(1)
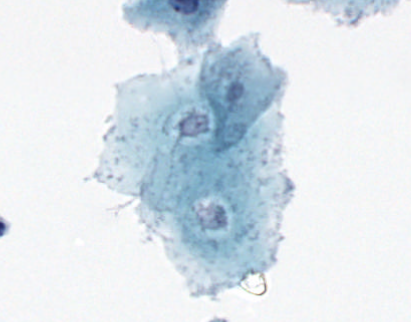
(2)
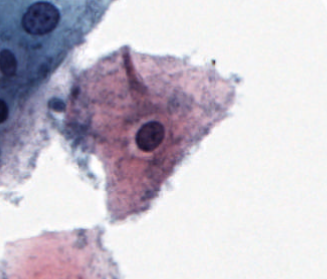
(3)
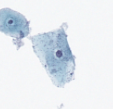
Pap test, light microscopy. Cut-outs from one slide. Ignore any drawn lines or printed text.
Image 1: squamous cell(s) with a perinuclear halo
Image 2: squamous cell(s) with a perinuclear halo
Image 3: squamous cell(s) with a perinuclear halo